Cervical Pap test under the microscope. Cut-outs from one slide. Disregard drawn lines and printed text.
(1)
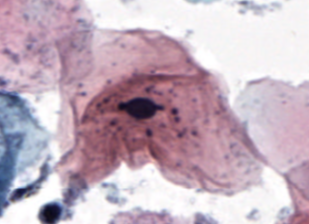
Superficial squamous cell(s).
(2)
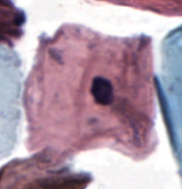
Seen here: superficial squamous cell(s) (category: normal cellular component).
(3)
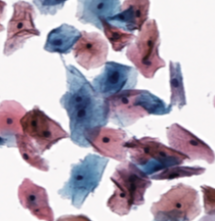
Fungal organisms morphologically consistent with Candida spp. Category: organism.
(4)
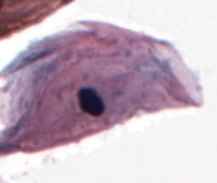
This shows superficial squamous cell(s).
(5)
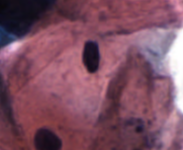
Superficial squamous cell(s). Category: normal cellular component.
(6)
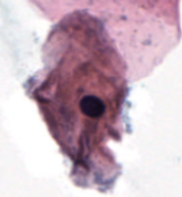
The finding here is superficial squamous cell(s).
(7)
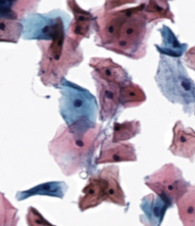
Fungal organisms morphologically consistent with Candida spp.
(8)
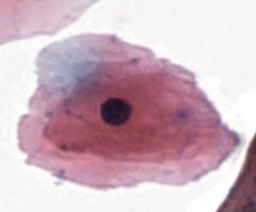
Read as superficial squamous cell(s).